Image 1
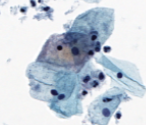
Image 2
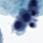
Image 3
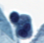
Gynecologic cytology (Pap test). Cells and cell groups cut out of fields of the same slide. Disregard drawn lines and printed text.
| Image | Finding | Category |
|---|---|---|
| 1 | Gardnerella vaginalis (shift in flora suggestive of bacterial vaginosis) | organism |
| 2 | ASC-H | epithelial cell abnormality, squamous |
| 3 | squamous metaplasia | non-neoplastic finding |